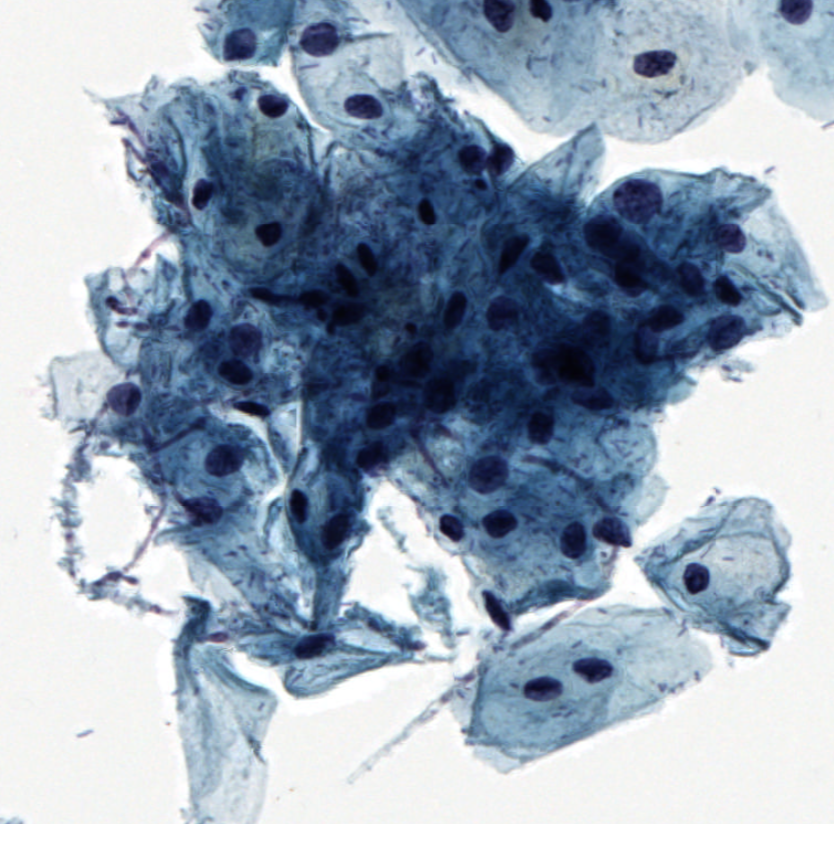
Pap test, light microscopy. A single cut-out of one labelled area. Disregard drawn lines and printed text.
Interpretation: Candida spp.